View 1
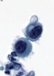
Gynecologic cytology (Pap test).
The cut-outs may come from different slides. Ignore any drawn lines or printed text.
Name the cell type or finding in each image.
High-grade squamous intraepithelial lesion (HSIL).
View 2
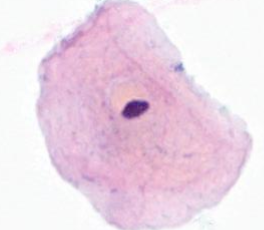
Interpretation: superficial squamous cell(s).
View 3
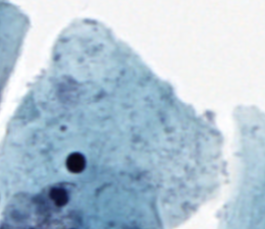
Read as superficial squamous cell(s).
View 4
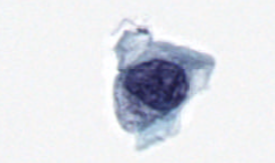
This shows ASC-H.
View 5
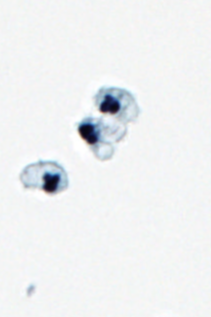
Interpretation: neutrophil(s).
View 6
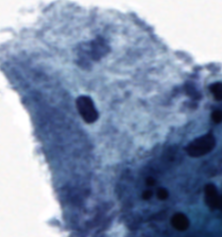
Read as Gardnerella vaginalis (shift in flora suggestive of bacterial vaginosis).
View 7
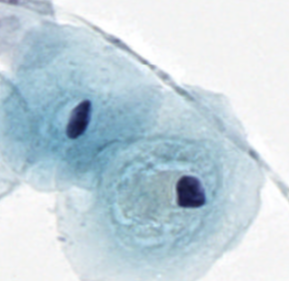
Interpretation: superficial squamous cell(s).
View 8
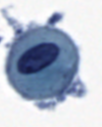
Interpretation: parabasal cell(s).